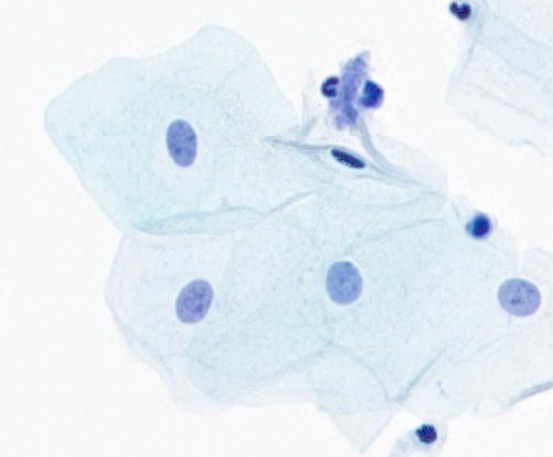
Cervical cytology, Papanicolaou stain.
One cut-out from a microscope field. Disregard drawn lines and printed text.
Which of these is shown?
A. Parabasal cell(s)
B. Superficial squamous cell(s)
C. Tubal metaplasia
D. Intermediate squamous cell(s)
D. Intermediate squamous cell(s)